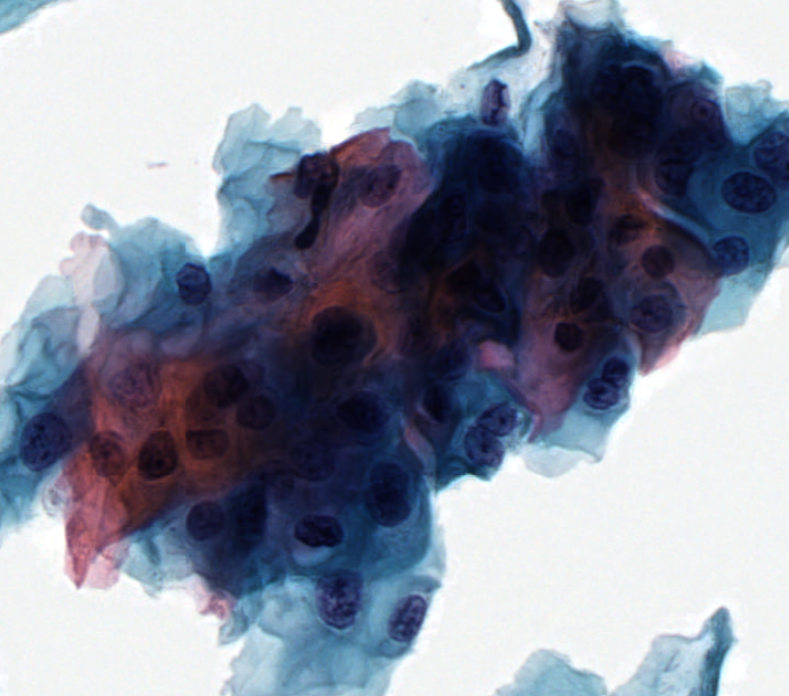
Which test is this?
Papanicolaou-stained cervical cytology.
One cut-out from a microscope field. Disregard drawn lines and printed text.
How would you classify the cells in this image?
Read as LSIL.